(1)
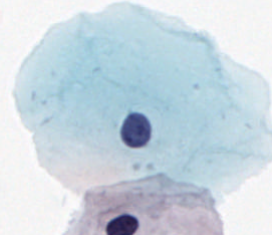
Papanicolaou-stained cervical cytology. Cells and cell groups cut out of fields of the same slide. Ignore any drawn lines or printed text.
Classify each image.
Interpretation: superficial squamous cell(s).
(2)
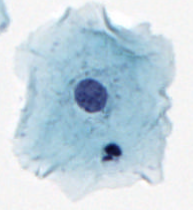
Interpretation: intermediate squamous cell(s).
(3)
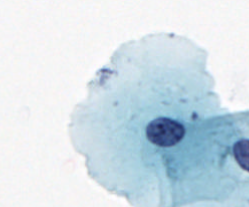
Seen here: intermediate squamous cell(s) (category: normal cellular component).
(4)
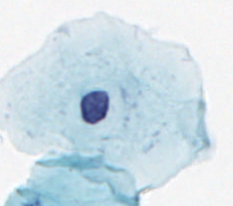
Interpretation: intermediate squamous cell(s).